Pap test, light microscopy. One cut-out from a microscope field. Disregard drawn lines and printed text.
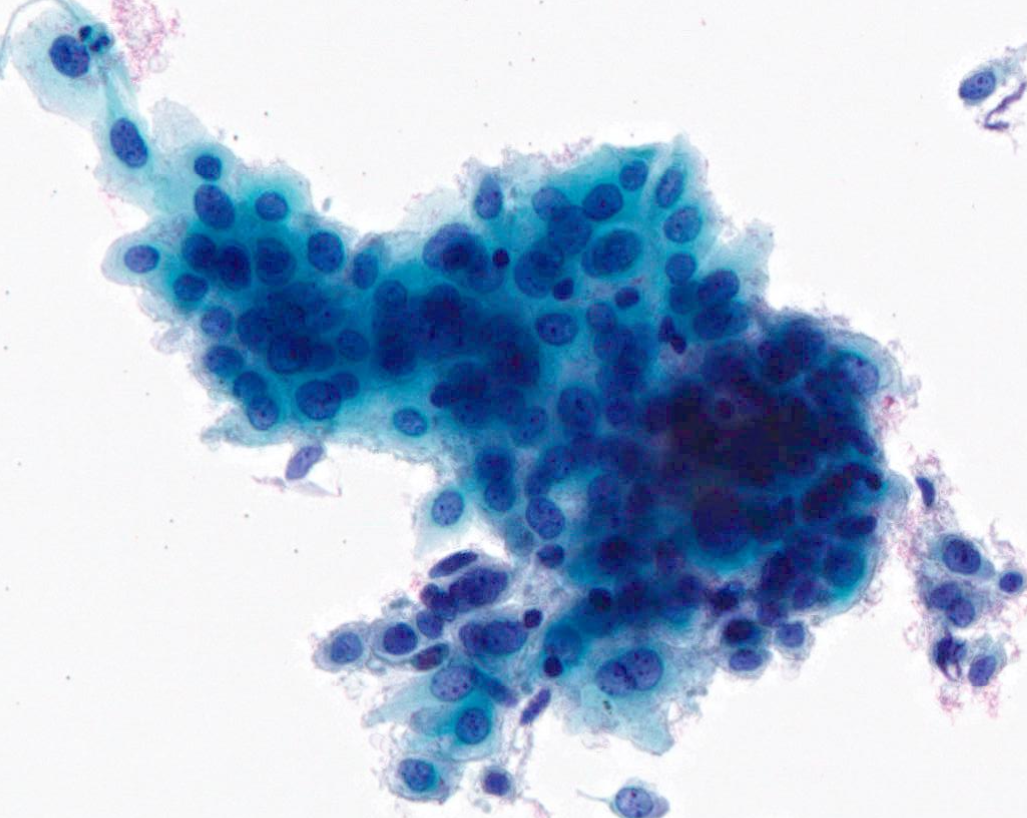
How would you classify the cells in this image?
Seen here: high-grade squamous intraepithelial lesion (HSIL) (category: epithelial cell abnormality, squamous).